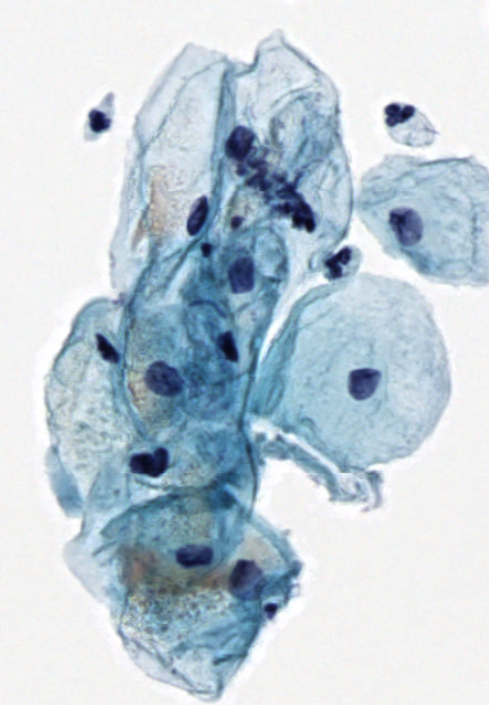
Cervical Pap test under the microscope.
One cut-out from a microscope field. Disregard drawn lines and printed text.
Intermediate squamous cell(s).